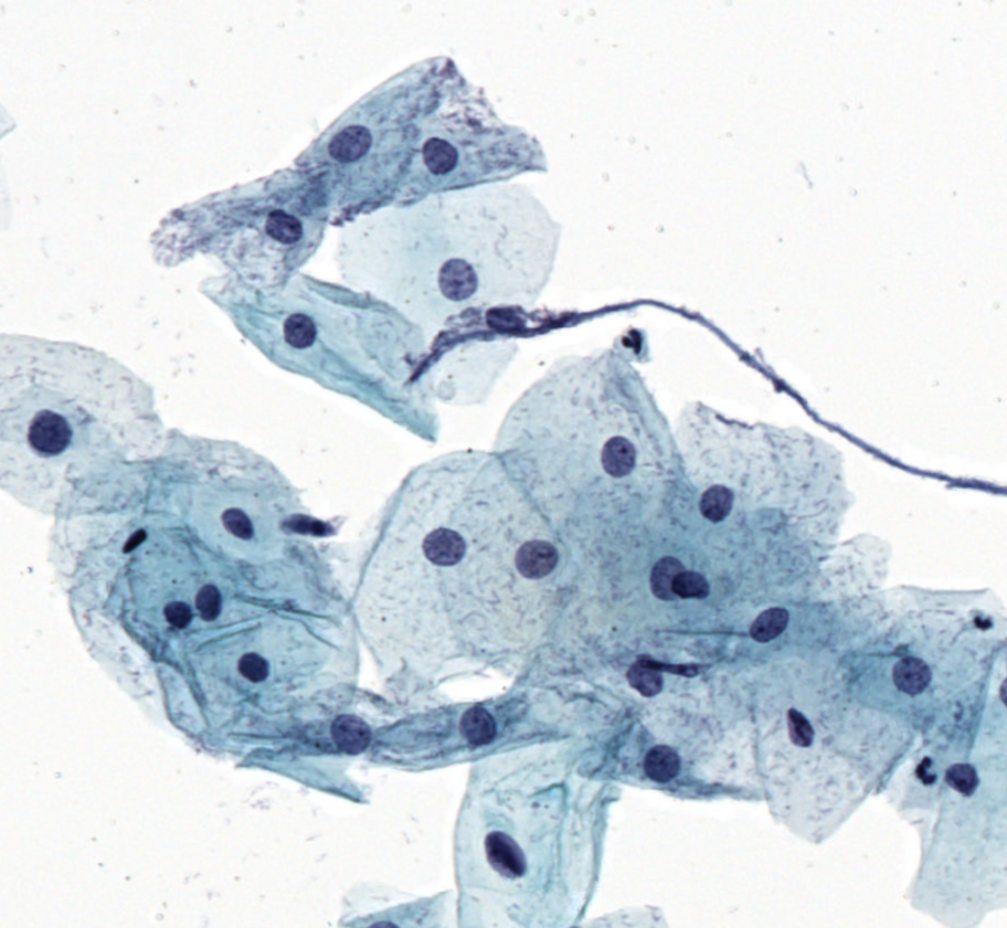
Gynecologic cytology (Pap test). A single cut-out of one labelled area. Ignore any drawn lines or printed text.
{"finding": "intermediate squamous cell(s)", "category": "normal cellular component"}